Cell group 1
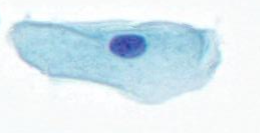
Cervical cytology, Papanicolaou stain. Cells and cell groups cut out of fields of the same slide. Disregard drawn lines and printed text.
Finding: intermediate squamous cell(s)
Category: normal cellular component
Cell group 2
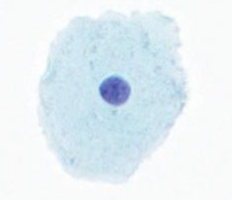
Finding: intermediate squamous cell(s)
Category: normal cellular component
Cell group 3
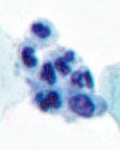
Finding: polymorphonuclear neutrophil(s)
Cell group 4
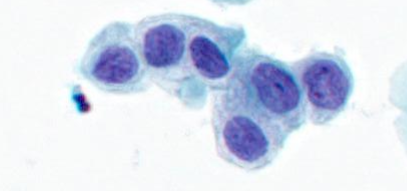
Finding: high-grade squamous intraepithelial lesion (HSIL)
Category: epithelial cell abnormality, squamous
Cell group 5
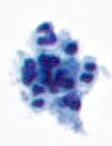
Finding: polymorphonuclear neutrophil(s)